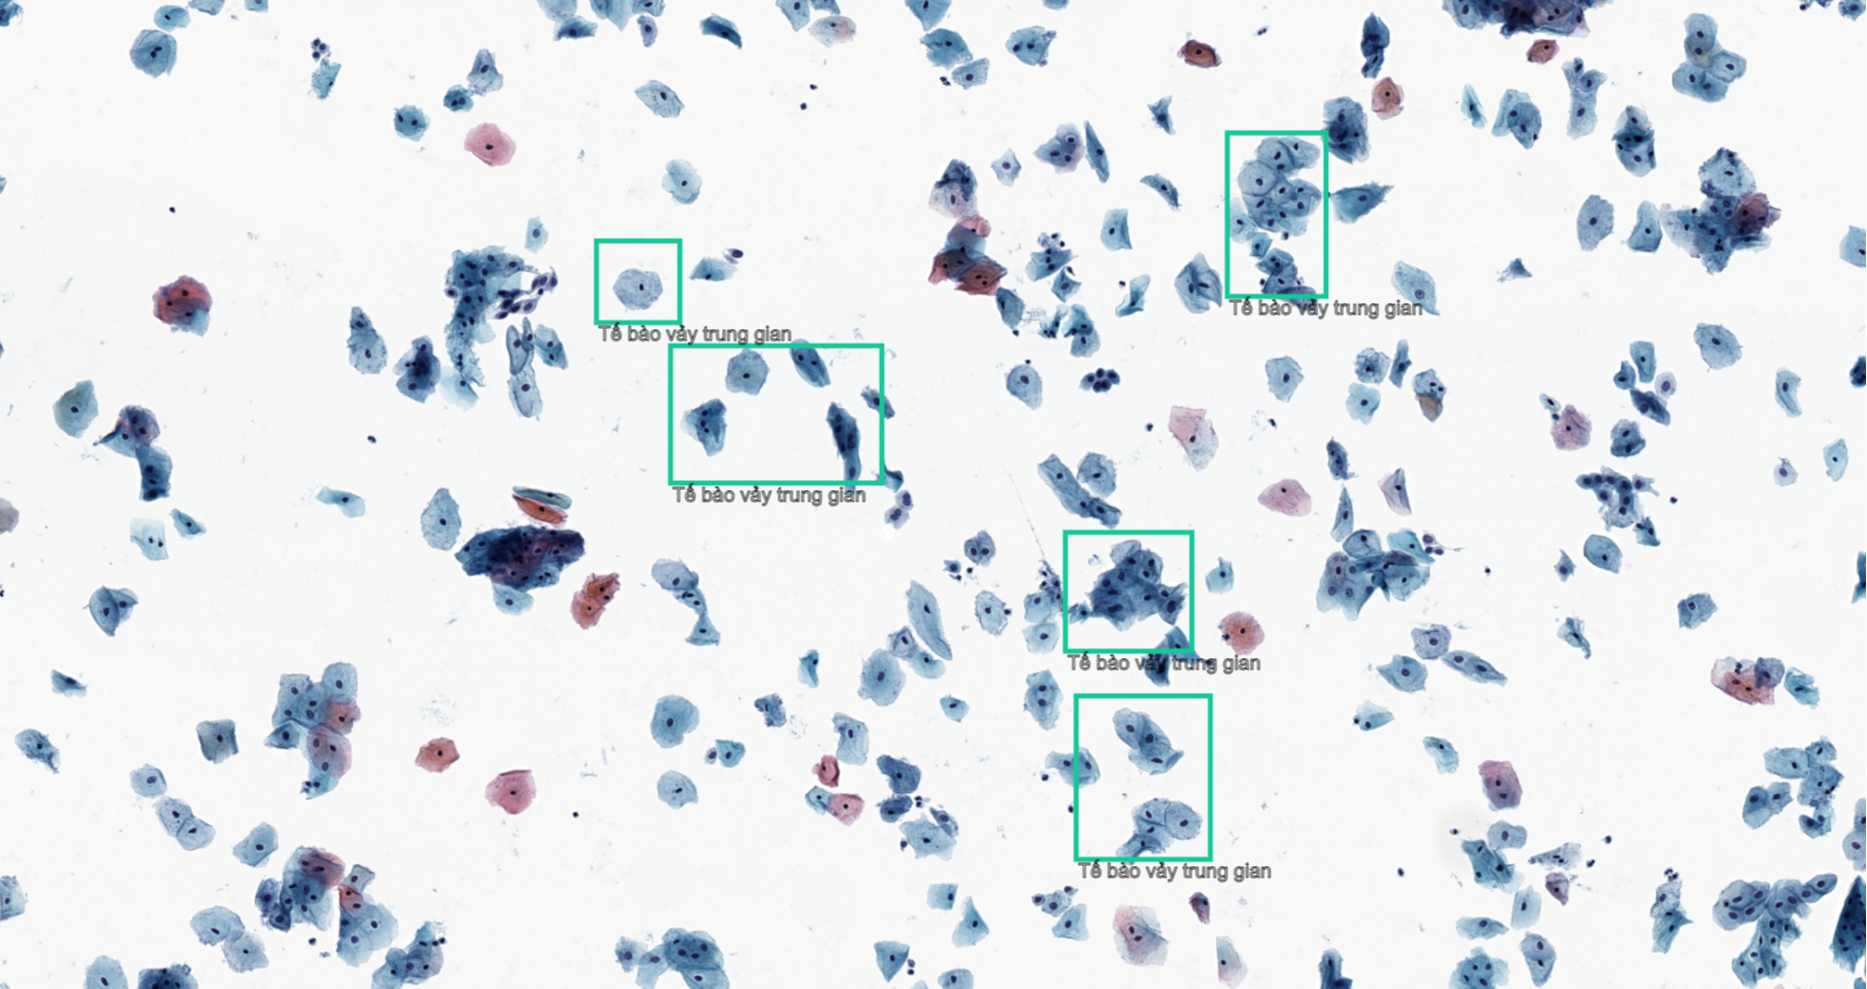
Cervical Pap test under the microscope.
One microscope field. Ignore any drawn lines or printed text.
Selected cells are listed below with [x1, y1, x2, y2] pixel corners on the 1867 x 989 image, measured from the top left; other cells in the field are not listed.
Superficial squamous cell(s) at [389, 713, 546, 841]
Superficial squamous cell(s) at [463, 116, 523, 194]
Superficial squamous cell(s) at [597, 241, 680, 323]
Intermediate squamous cell(s) at [671, 346, 882, 484]
Intermediate squamous cell(s) at [1066, 533, 1192, 652]
Superficial squamous cell(s) at [1228, 133, 1327, 297]